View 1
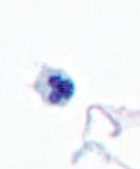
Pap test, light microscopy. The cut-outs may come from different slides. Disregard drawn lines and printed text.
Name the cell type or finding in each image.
Interpretation: neutrophil(s).
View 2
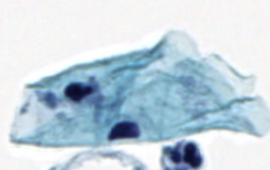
This shows superficial squamous cell(s).